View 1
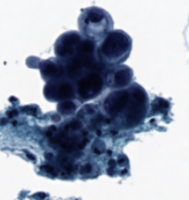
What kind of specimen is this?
Papanicolaou-stained cervical cytology.
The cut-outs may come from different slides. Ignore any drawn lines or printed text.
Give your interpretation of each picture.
Seen here: adenocarcinoma in situ (category: epithelial cell abnormality, glandular).
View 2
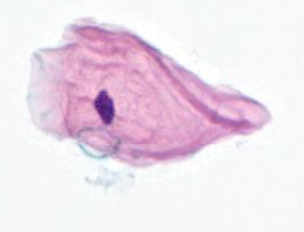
This shows superficial squamous cell(s).
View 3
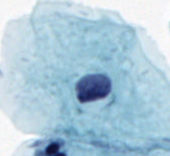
Read as intermediate squamous cell(s).
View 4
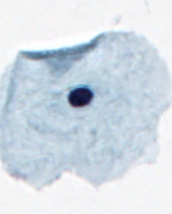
This shows intermediate squamous cell(s).